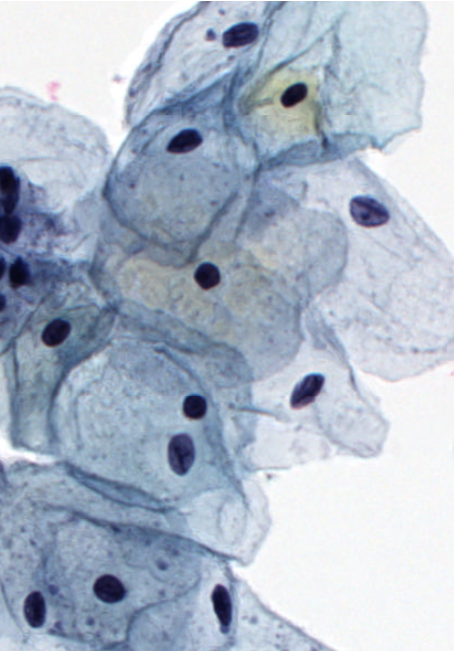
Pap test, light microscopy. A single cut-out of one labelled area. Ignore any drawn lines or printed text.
Finding: intermediate squamous cell(s)
Category: normal cellular component